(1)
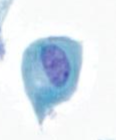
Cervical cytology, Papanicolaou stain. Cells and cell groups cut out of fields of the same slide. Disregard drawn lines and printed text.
Finding: squamous metaplasia
Category: non-neoplastic finding
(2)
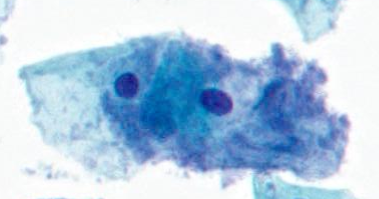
Finding: Gardnerella vaginalis
Category: organism
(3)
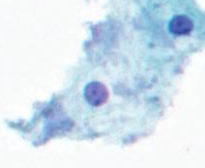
Finding: Gardnerella vaginalis
Category: organism
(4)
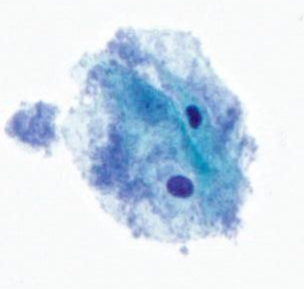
Finding: Gardnerella vaginalis
Category: organism